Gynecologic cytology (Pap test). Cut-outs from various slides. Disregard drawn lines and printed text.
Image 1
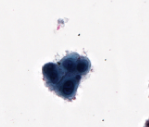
This shows HSIL.
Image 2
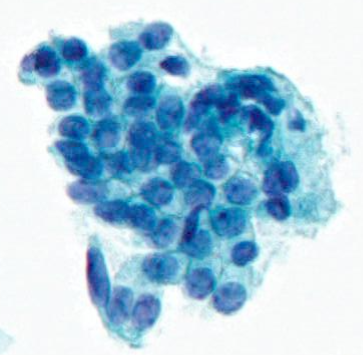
Endocervical cell(s).
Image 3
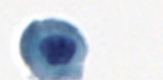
Read as squamous metaplasia.
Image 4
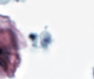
Interpretation: Trichomonas vaginalis.
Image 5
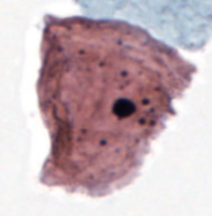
Interpretation: superficial squamous cell(s).